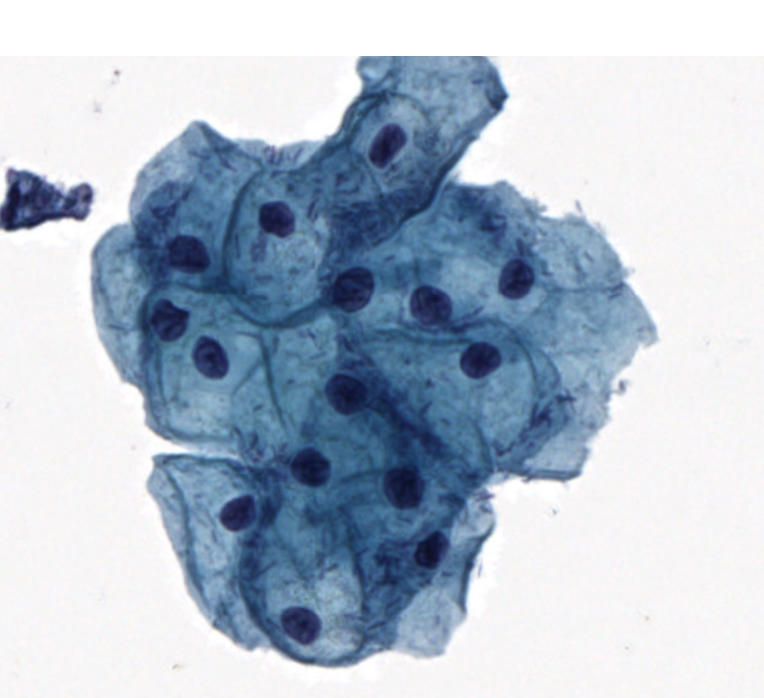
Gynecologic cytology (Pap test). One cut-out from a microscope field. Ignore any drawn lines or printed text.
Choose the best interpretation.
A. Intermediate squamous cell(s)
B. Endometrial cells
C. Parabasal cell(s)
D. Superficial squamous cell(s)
A. Intermediate squamous cell(s)